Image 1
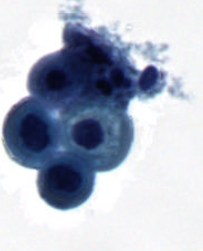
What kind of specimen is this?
Papanicolaou-stained cervical cytology.
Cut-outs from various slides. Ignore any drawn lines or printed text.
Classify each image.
Parabasal cell(s). Category: normal cellular component.
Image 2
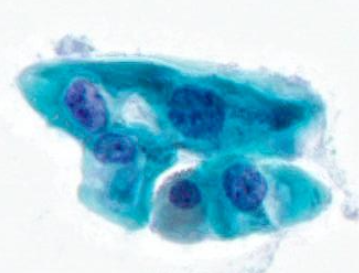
The finding here is ASC-US.
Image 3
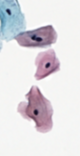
Seen here: superficial squamous cell(s) (category: normal cellular component).
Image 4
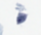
This shows Trichomonas vaginalis.